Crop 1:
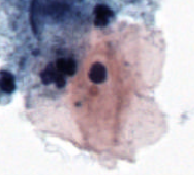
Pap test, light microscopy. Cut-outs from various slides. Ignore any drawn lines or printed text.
Finding: superficial squamous cell(s)
Category: normal cellular component
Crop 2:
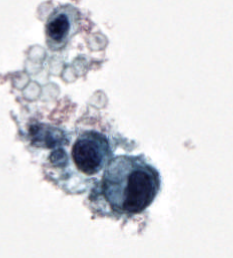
Finding: atypical endocervical cells, not otherwise specified
Category: epithelial cell abnormality, glandular
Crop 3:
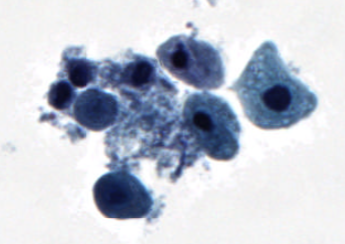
Finding: parabasal cell(s)
Category: normal cellular component